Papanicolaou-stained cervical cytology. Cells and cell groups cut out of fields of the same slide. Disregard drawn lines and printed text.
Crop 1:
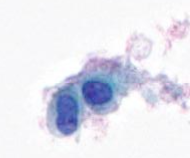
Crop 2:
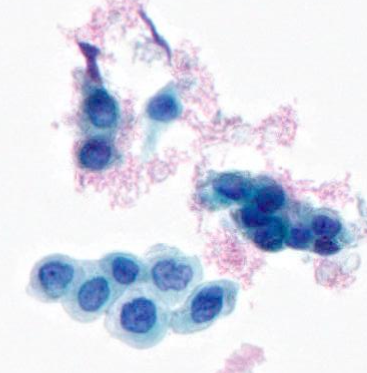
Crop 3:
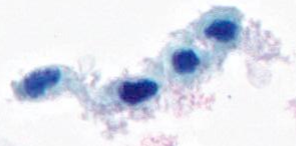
{"crop_1": "HSIL", "crop_2": "HSIL", "crop_3": "HSIL"}